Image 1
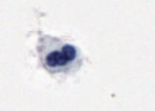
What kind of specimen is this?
Papanicolaou-stained cervical cytology.
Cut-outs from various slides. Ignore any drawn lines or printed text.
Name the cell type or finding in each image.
Polymorphonuclear neutrophil(s).
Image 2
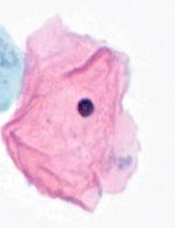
Superficial squamous cell(s).
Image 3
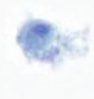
The finding here is Trichomonas vaginalis.
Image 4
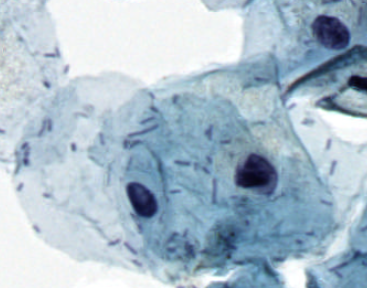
Interpretation: intermediate squamous cell(s).
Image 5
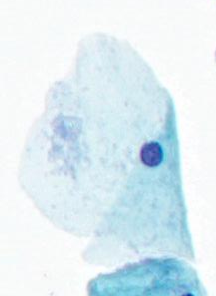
This shows intermediate squamous cell(s).
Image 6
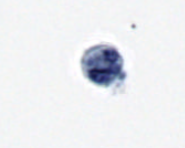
The finding here is polymorphonuclear neutrophil(s).
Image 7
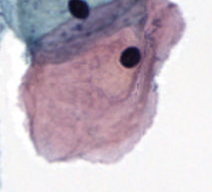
This shows superficial squamous cell(s).
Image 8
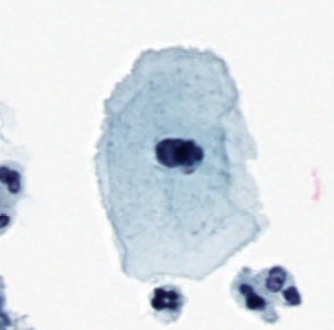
This shows intermediate squamous cell(s).